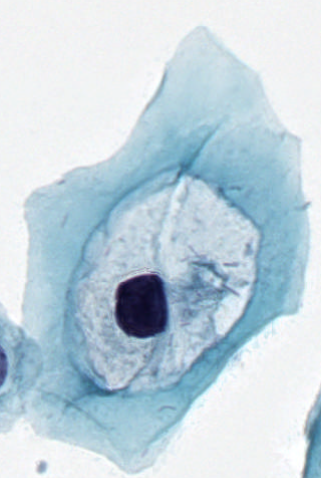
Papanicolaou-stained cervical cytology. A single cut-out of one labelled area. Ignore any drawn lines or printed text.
Finding: low-grade squamous intraepithelial lesion (LSIL)
Category: epithelial cell abnormality, squamous